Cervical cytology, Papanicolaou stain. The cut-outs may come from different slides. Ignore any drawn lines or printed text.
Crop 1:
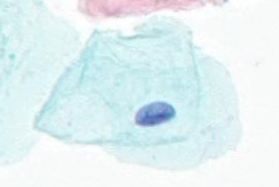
{"finding": "intermediate squamous cell(s)", "category": "normal cellular component"}
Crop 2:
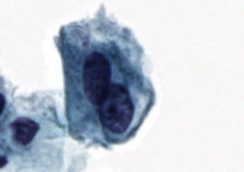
{"finding": "LSIL", "category": "epithelial cell abnormality, squamous"}
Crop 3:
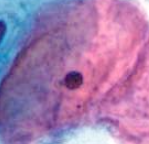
{"finding": "superficial squamous cell(s)", "category": "normal cellular component"}
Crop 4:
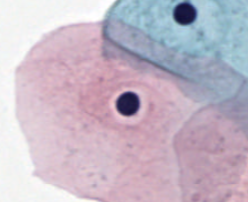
{"finding": "superficial squamous cell(s)", "category": "normal cellular component"}
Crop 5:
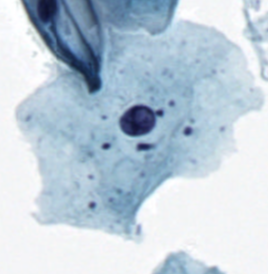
{"finding": "intermediate squamous cell(s)", "category": "normal cellular component"}
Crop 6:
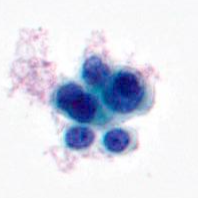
{"finding": "HSIL", "category": "epithelial cell abnormality, squamous"}